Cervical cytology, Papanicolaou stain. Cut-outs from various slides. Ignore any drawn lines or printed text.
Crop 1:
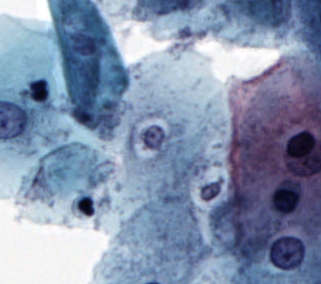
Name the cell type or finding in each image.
The finding here is squamous cell(s) with a perinuclear halo.
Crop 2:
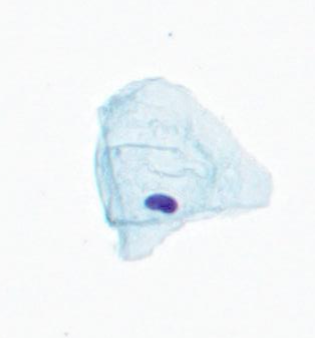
This shows superficial squamous cell(s).
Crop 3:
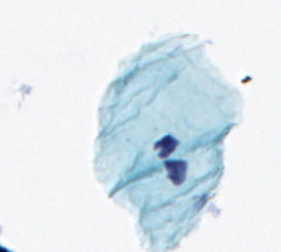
This shows intermediate squamous cell(s).
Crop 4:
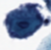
Shift in flora suggestive of bacterial vaginosis. Category: organism.
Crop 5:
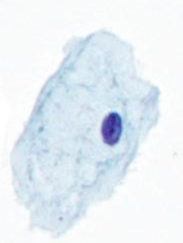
The finding here is intermediate squamous cell(s).
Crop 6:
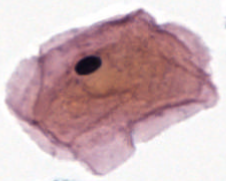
Interpretation: superficial squamous cell(s).